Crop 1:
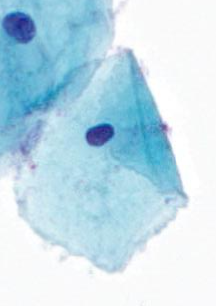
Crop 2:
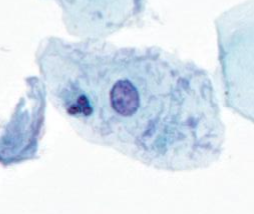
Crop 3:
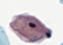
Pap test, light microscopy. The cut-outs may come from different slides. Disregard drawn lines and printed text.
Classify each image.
Crop 1: superficial squamous cell(s)
Crop 2: intermediate squamous cell(s)
Crop 3: superficial squamous cell(s)